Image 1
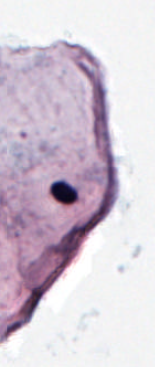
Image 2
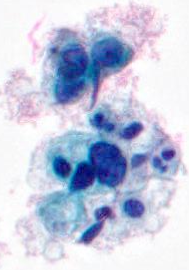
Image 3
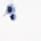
Papanicolaou-stained cervical cytology.
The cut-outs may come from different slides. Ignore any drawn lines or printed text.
Image 1: superficial squamous cell(s)
Image 2: high-grade squamous intraepithelial lesion (HSIL)
Image 3: neutrophil(s)